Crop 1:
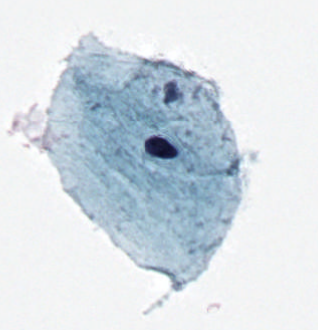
Papanicolaou-stained cervical cytology.
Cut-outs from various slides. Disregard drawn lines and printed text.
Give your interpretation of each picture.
Read as superficial squamous cell(s).
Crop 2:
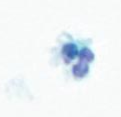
Read as neutrophil(s).
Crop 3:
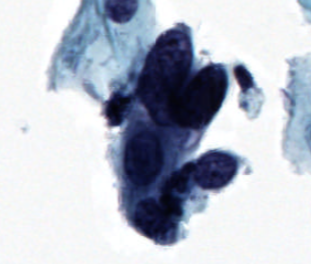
Adenocarcinoma, not otherwise specified.
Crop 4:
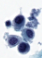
HSIL. Category: epithelial cell abnormality, squamous.
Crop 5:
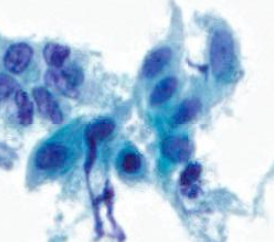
The finding here is squamous metaplasia.